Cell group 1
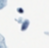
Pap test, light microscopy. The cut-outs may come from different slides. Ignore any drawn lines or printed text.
{"finding": "Trichomonas vaginalis", "category": "organism"}
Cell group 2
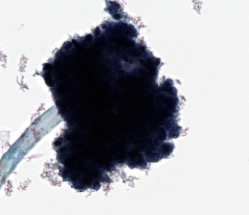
{"finding": "HSIL", "category": "epithelial cell abnormality, squamous"}
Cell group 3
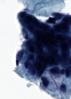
{"finding": "HSIL", "category": "epithelial cell abnormality, squamous"}
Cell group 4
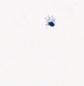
{"finding": "neutrophil(s)"}
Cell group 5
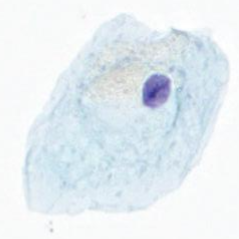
{"finding": "intermediate squamous cell(s)", "category": "normal cellular component"}